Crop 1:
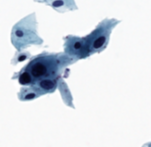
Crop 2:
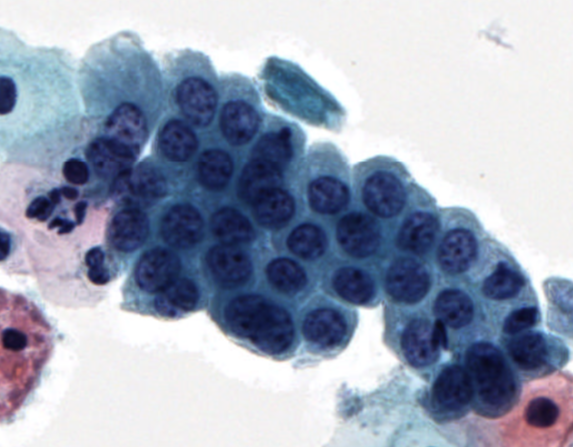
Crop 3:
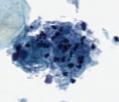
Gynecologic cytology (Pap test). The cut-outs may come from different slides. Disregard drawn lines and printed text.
Crop 1: ASC-H
Crop 2: endocervical cell(s)
Crop 3: polymorphonuclear neutrophil(s)